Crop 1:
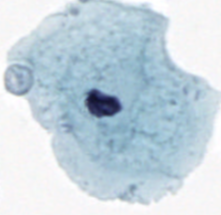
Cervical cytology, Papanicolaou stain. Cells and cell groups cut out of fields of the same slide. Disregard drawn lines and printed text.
The finding here is superficial squamous cell(s).
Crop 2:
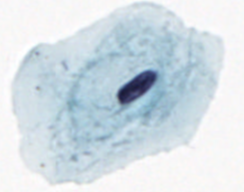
Read as superficial squamous cell(s).
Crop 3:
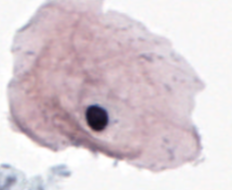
Superficial squamous cell(s).
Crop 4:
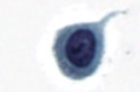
The finding here is ASC-H.
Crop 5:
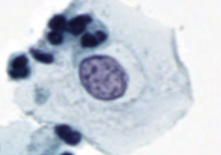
Seen here: atypical squamous cells of undetermined significance (ASC-US) (category: epithelial cell abnormality, squamous).